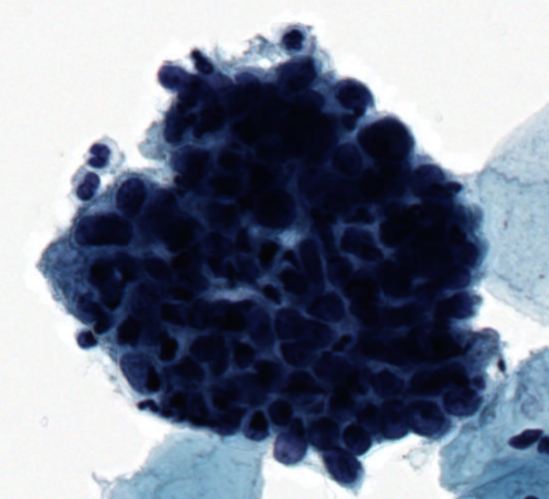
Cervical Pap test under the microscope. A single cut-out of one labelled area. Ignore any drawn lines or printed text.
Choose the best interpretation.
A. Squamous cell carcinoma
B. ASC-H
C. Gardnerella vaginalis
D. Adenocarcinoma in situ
D. Adenocarcinoma in situ